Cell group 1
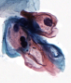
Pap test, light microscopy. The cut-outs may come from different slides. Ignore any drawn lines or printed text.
{"finding": "LSIL", "category": "epithelial cell abnormality, squamous"}
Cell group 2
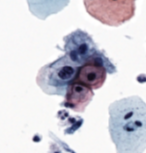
{"finding": "LSIL", "category": "epithelial cell abnormality, squamous"}
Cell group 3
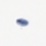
{"finding": "Trichomonas vaginalis", "category": "organism"}
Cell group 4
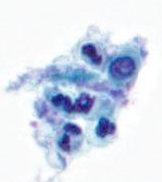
{"finding": "neutrophil(s)"}
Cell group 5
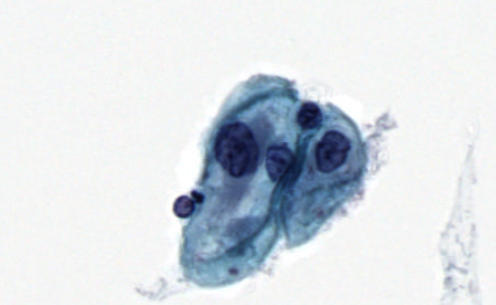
{"finding": "LSIL", "category": "epithelial cell abnormality, squamous"}
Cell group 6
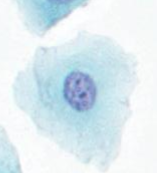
{"finding": "intermediate squamous cell(s)", "category": "normal cellular component"}